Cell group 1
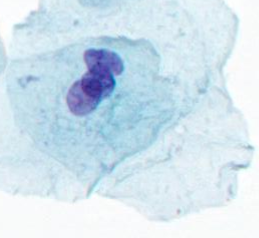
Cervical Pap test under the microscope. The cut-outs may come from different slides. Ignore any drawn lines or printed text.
Interpretation: intermediate squamous cell(s).
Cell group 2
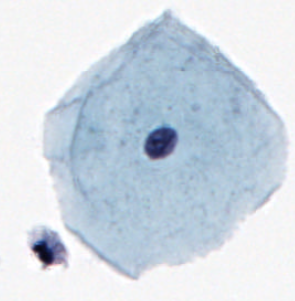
Intermediate squamous cell(s). Category: normal cellular component.